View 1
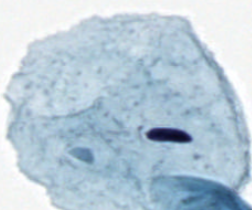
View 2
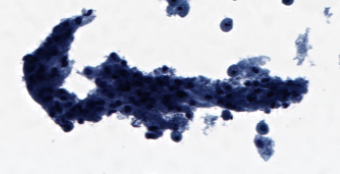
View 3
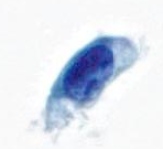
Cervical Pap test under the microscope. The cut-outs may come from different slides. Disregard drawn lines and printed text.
View 1: superficial squamous cell(s)
View 2: parabasal cell(s)
View 3: cellular changes consistent with herpes simplex virus